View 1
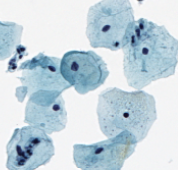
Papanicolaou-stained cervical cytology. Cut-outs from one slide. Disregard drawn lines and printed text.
Intermediate squamous cell(s). Category: normal cellular component.
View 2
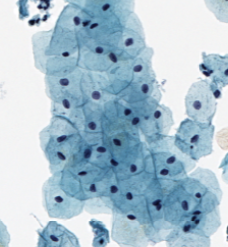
Seen here: intermediate squamous cell(s) (category: normal cellular component).
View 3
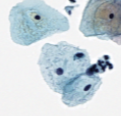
Seen here: intermediate squamous cell(s) (category: normal cellular component).
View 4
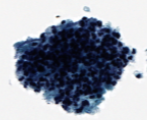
Interpretation: polymorphonuclear neutrophil(s).
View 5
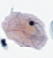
This shows superficial squamous cell(s).
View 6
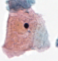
Read as superficial squamous cell(s).